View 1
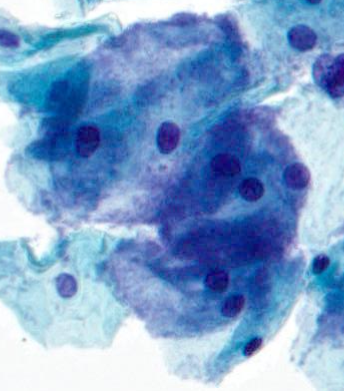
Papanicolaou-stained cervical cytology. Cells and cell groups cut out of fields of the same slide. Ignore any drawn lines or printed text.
Finding: Gardnerella vaginalis (shift in flora suggestive of bacterial vaginosis)
Category: organism
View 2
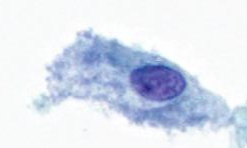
Finding: squamous metaplasia
Category: non-neoplastic finding
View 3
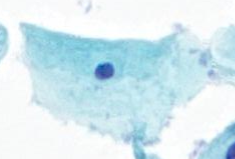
Finding: superficial squamous cell(s)
Category: normal cellular component
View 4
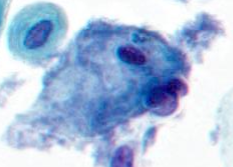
Finding: Gardnerella vaginalis (shift in flora suggestive of bacterial vaginosis)
Category: organism